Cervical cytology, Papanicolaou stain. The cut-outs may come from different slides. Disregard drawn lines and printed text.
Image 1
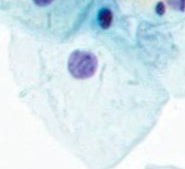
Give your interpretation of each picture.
Seen here: intermediate squamous cell(s) (category: normal cellular component).
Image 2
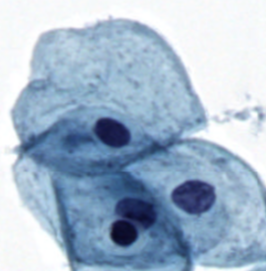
Seen here: intermediate squamous cell(s) (category: normal cellular component).
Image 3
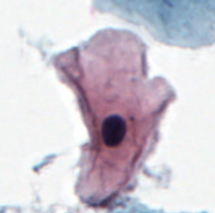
The finding here is superficial squamous cell(s).
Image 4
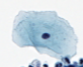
Superficial squamous cell(s). Category: normal cellular component.
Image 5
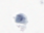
Trichomonas vaginalis.
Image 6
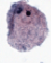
Shift in flora suggestive of bacterial vaginosis.